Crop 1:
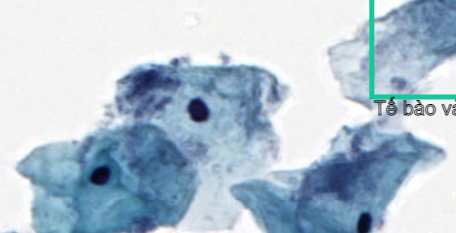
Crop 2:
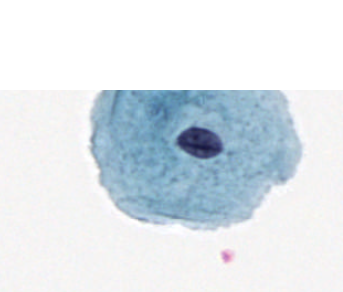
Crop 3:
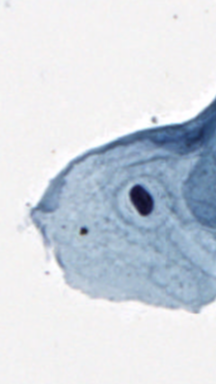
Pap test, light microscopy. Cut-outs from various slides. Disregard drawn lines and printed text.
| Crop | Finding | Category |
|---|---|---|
| 1 | intermediate squamous cell(s) | normal cellular component |
| 2 | intermediate squamous cell(s) | normal cellular component |
| 3 | superficial squamous cell(s) | normal cellular component |